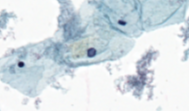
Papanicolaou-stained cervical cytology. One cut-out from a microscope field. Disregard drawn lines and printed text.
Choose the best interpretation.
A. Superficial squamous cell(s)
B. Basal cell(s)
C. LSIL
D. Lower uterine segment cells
A. Superficial squamous cell(s)